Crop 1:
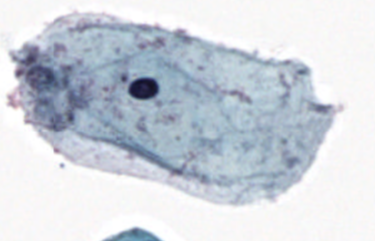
Cervical Pap test under the microscope.
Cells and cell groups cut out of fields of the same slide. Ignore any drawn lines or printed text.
{"finding": "superficial squamous cell(s)", "category": "normal cellular component"}
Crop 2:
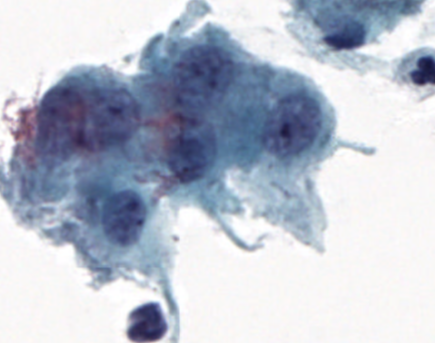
{"finding": "squamous metaplasia", "category": "non-neoplastic finding"}
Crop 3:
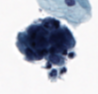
{"finding": "endocervical cell(s)", "category": "normal cellular component"}
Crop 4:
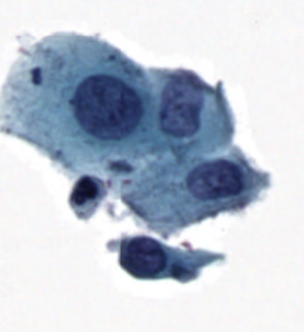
{"finding": "squamous metaplasia", "category": "non-neoplastic finding"}